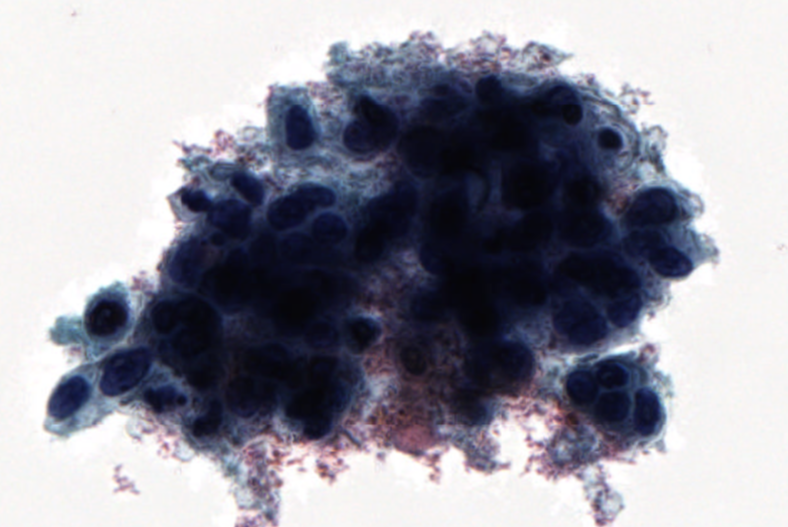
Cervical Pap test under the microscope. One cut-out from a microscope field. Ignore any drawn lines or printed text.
The finding here is squamous cell carcinoma.